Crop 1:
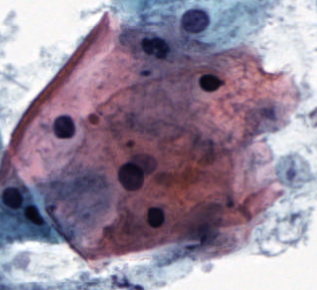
Papanicolaou-stained cervical cytology.
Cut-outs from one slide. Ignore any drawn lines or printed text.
Seen here: superficial squamous cell(s) (category: normal cellular component).
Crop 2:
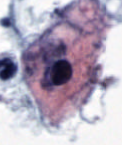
Superficial squamous cell(s).
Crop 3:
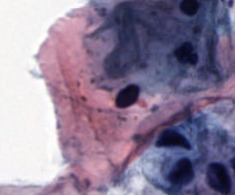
Read as superficial squamous cell(s).
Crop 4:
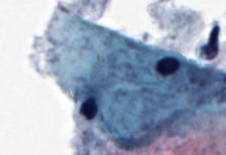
Intermediate squamous cell(s). Category: normal cellular component.
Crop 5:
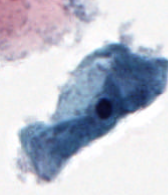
The finding here is superficial squamous cell(s).
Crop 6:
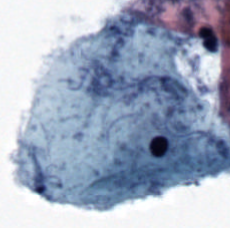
Intermediate squamous cell(s). Category: normal cellular component.
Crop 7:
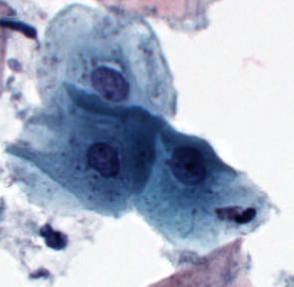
The finding here is intermediate squamous cell(s).
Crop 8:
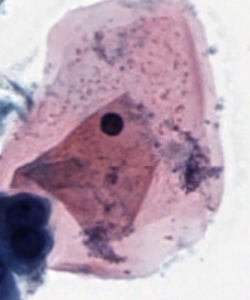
Seen here: superficial squamous cell(s) (category: normal cellular component).